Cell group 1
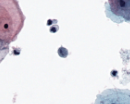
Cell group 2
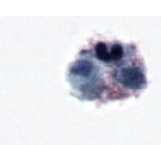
Pap test, light microscopy.
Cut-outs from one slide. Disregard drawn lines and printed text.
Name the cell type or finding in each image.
Cell group 1: Trichomonas vaginalis
Cell group 2: Trichomonas vaginalis